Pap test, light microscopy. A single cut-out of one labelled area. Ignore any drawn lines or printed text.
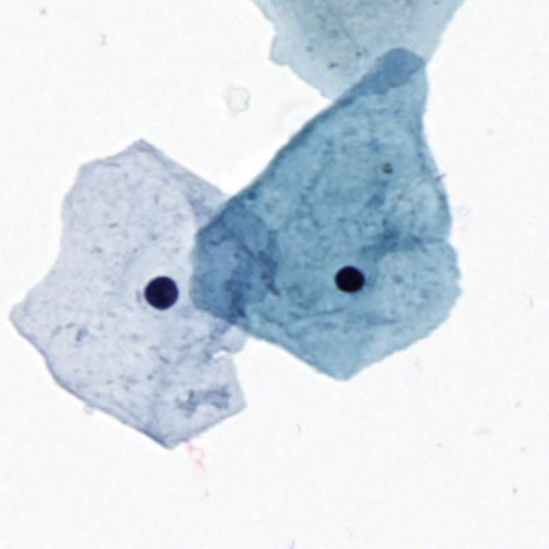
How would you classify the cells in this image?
The finding here is superficial squamous cell(s).